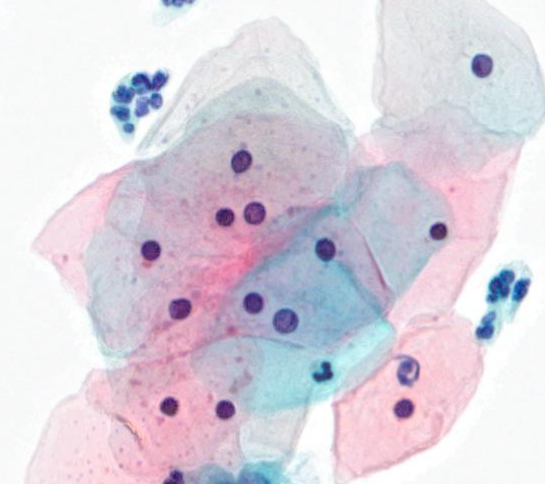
Cervical Pap test under the microscope.
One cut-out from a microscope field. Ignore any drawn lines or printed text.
{"finding": "superficial squamous cell(s)", "category": "normal cellular component"}